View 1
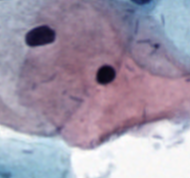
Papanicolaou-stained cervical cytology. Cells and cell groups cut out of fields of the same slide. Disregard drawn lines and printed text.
Seen here: superficial squamous cell(s) (category: normal cellular component).
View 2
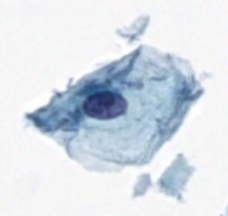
Intermediate squamous cell(s).
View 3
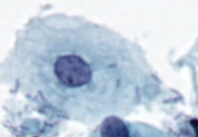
Parabasal cell(s).
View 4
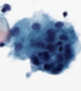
The finding here is squamous metaplasia.